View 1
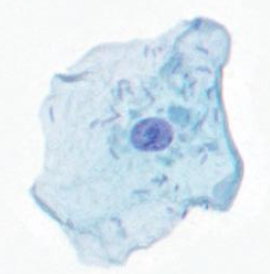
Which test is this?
Cervical cytology, Papanicolaou stain.
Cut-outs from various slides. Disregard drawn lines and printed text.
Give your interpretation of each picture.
Read as intermediate squamous cell(s).
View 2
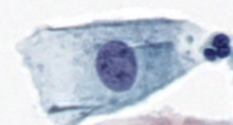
Intermediate squamous cell(s).
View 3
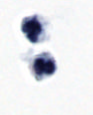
Neutrophil(s).
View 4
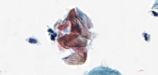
Seen here: keratotic change (category: non-neoplastic finding).
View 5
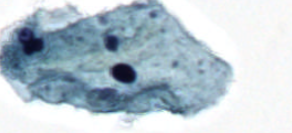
Superficial squamous cell(s).